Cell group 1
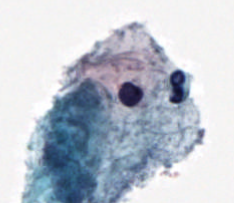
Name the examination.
Gynecologic cytology (Pap test).
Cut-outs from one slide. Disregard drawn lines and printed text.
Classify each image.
Seen here: superficial squamous cell(s) (category: normal cellular component).
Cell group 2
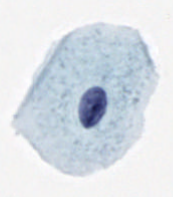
Interpretation: intermediate squamous cell(s).
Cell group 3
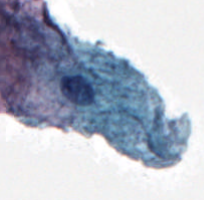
Intermediate squamous cell(s). Category: normal cellular component.
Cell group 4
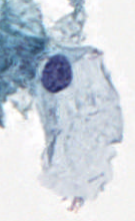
Interpretation: intermediate squamous cell(s).
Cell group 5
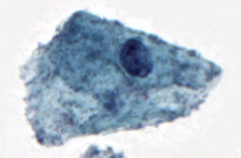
This shows intermediate squamous cell(s).
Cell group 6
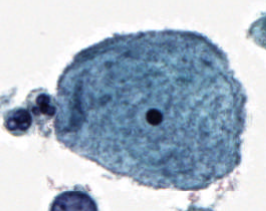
Seen here: superficial squamous cell(s) (category: normal cellular component).
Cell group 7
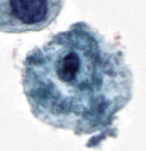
Intermediate squamous cell(s). Category: normal cellular component.
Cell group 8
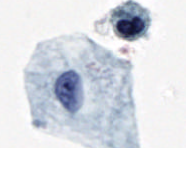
Seen here: intermediate squamous cell(s) (category: normal cellular component).